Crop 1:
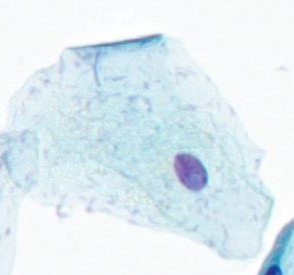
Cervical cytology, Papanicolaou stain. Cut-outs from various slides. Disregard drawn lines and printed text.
Interpretation: atypical squamous cells of undetermined significance (ASC-US).
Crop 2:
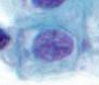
This shows atypical squamous cells of undetermined significance (ASC-US).
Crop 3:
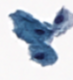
Read as squamous metaplasia.
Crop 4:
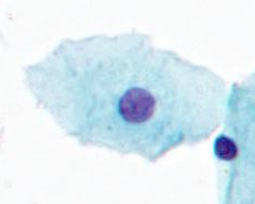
This shows intermediate squamous cell(s).
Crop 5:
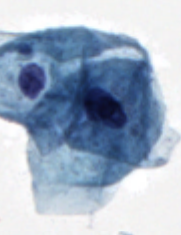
Intermediate squamous cell(s). Category: normal cellular component.
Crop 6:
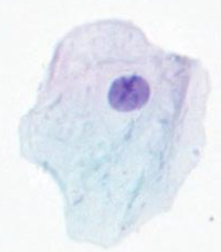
Intermediate squamous cell(s). Category: normal cellular component.
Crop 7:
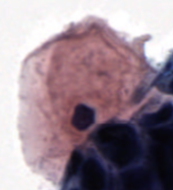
The finding here is superficial squamous cell(s).
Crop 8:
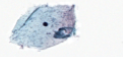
Gardnerella vaginalis.